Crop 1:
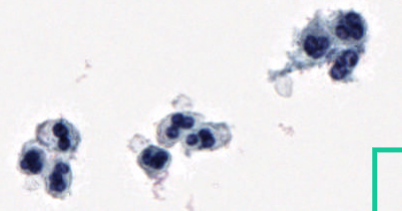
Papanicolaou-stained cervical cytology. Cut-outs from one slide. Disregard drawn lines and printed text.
Polymorphonuclear neutrophil(s).
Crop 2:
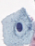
Seen here: squamous cell(s) with repair (category: non-neoplastic finding).
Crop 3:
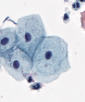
The finding here is intermediate squamous cell(s).
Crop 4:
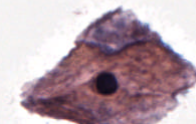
Superficial squamous cell(s).
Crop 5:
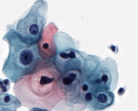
LSIL. Category: epithelial cell abnormality, squamous.
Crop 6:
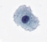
Read as parabasal cell(s).
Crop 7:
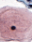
Superficial squamous cell(s). Category: normal cellular component.
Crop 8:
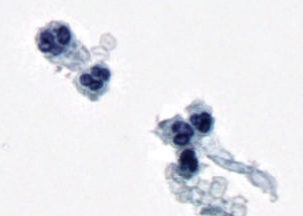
Interpretation: polymorphonuclear neutrophil(s).